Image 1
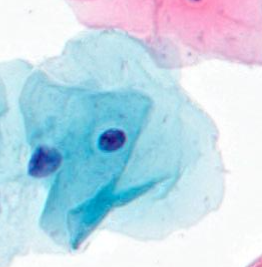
Cervical Pap test under the microscope.
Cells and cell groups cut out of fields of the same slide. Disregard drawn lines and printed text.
Finding: intermediate squamous cell(s)
Category: normal cellular component
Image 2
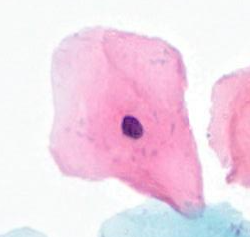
Finding: superficial squamous cell(s)
Category: normal cellular component
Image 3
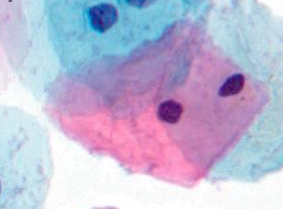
Finding: superficial squamous cell(s)
Category: normal cellular component
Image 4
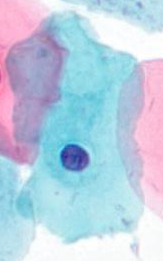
Finding: intermediate squamous cell(s)
Category: normal cellular component